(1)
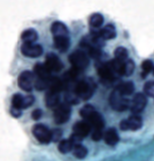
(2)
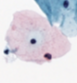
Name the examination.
Pap test, light microscopy.
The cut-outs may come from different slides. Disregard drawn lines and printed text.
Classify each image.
Image 1: polymorphonuclear neutrophil(s)
Image 2: superficial squamous cell(s)